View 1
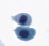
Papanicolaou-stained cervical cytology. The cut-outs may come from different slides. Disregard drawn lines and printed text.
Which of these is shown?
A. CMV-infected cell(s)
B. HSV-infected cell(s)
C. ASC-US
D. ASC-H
D. ASC-H
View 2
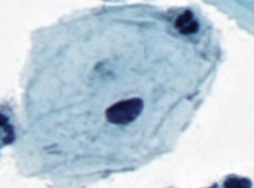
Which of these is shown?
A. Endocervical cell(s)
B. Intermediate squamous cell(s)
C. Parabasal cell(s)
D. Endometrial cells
B. Intermediate squamous cell(s)
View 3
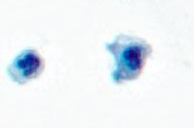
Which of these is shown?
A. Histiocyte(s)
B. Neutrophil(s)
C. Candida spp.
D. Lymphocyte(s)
B. Neutrophil(s)